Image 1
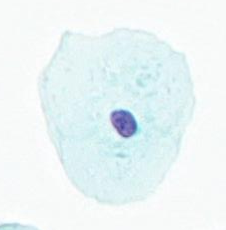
Papanicolaou-stained cervical cytology.
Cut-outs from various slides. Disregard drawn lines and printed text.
Intermediate squamous cell(s).
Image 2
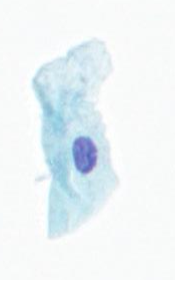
Intermediate squamous cell(s).
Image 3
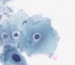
Read as squamous cell(s) with a perinuclear halo.